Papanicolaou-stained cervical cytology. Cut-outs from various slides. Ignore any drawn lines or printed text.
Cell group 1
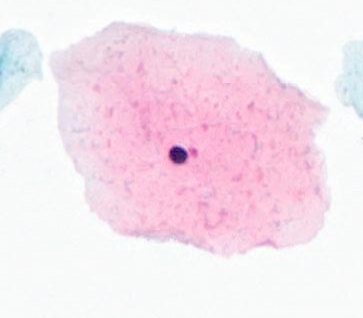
{"finding": "superficial squamous cell(s)", "category": "normal cellular component"}
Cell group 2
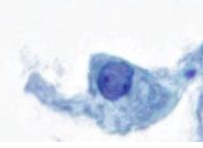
{"finding": "endocervical cell(s)", "category": "normal cellular component"}
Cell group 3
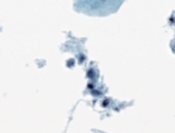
{"finding": "Trichomonas vaginalis", "category": "organism"}
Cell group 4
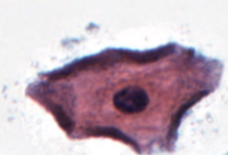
{"finding": "superficial squamous cell(s)", "category": "normal cellular component"}
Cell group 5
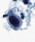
{"finding": "HSIL", "category": "epithelial cell abnormality, squamous"}